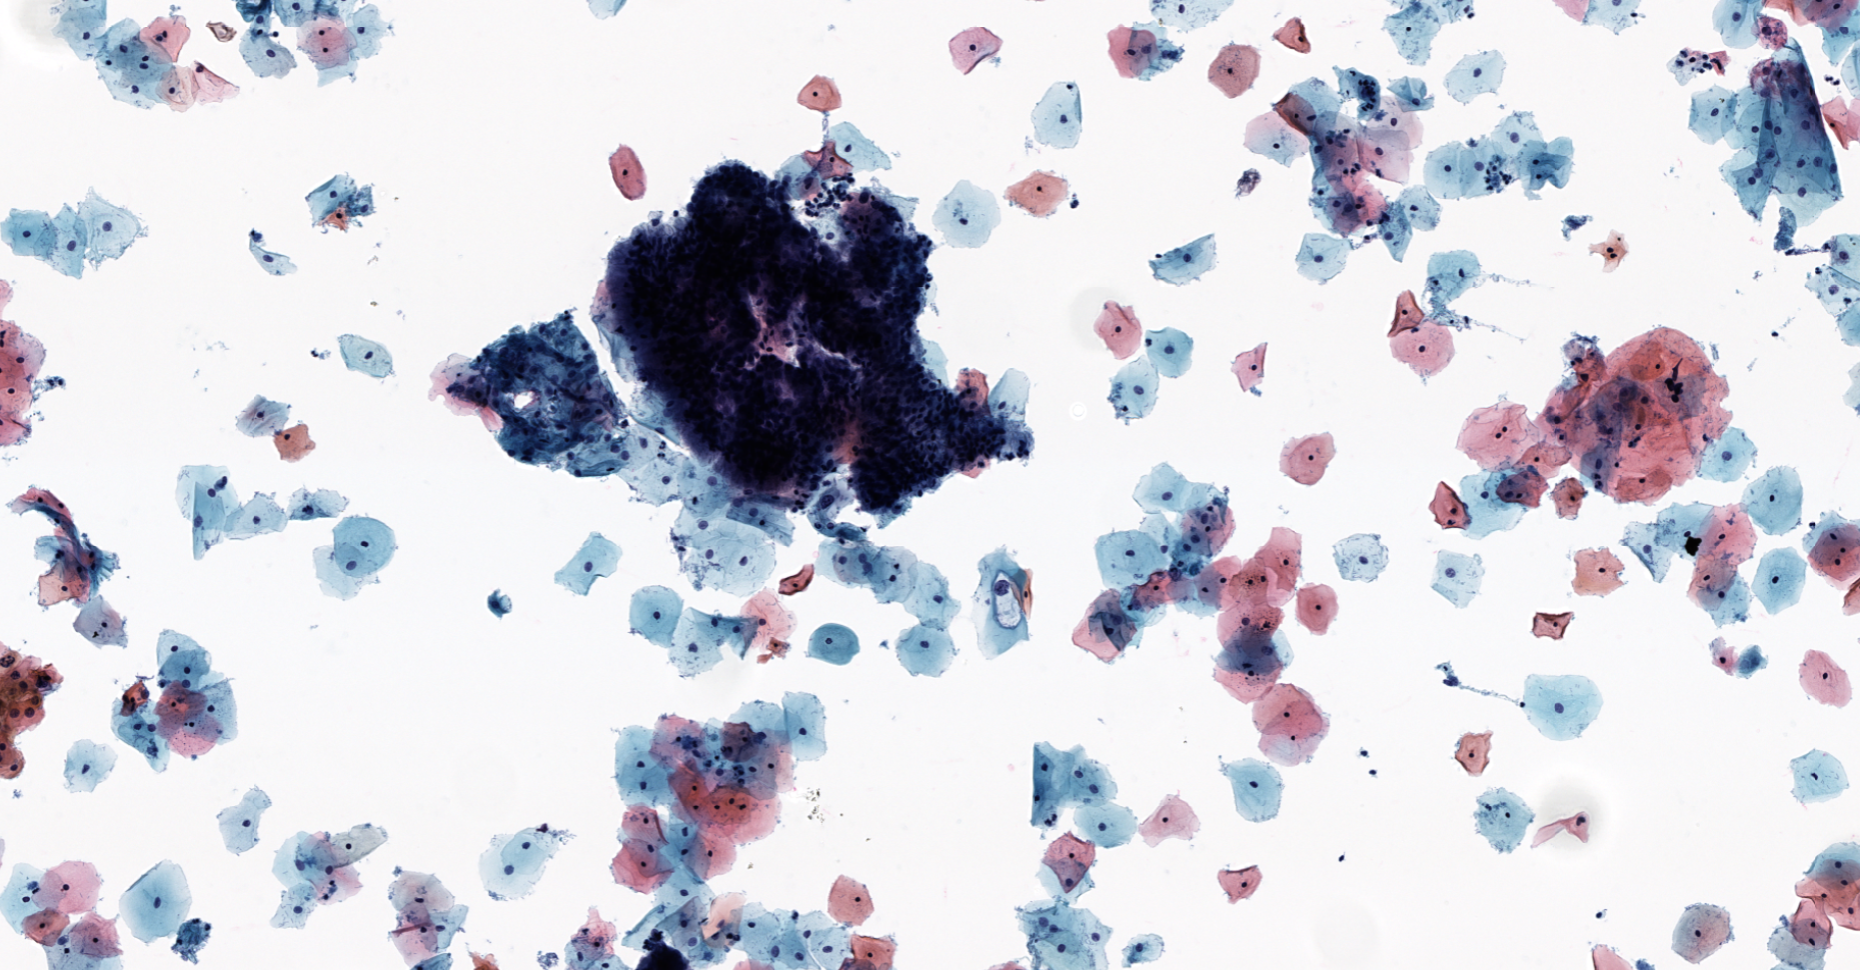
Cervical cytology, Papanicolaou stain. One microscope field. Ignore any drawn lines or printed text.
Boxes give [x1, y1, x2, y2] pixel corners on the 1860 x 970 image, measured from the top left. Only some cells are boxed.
Endocervical glandular cell(s) at [568, 150, 1101, 532]